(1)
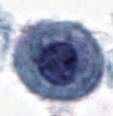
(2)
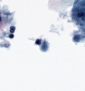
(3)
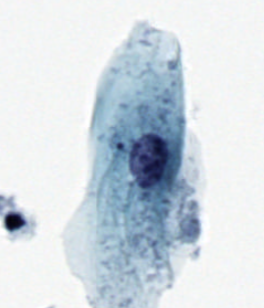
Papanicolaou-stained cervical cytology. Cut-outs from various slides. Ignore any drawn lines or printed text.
Image 1: parabasal cell(s)
Image 2: Trichomonas vaginalis
Image 3: intermediate squamous cell(s)